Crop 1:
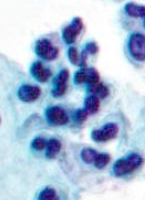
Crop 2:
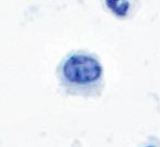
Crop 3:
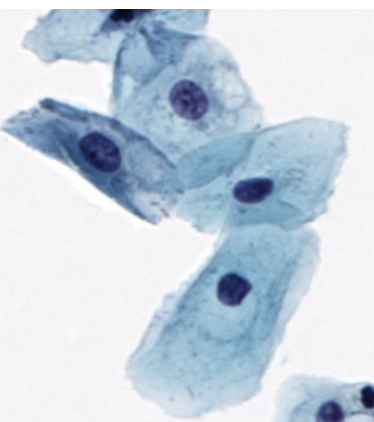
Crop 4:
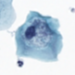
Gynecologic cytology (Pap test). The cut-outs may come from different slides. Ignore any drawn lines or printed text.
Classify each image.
Crop 1: polymorphonuclear neutrophil(s)
Crop 2: histiocyte(s)
Crop 3: intermediate squamous cell(s)
Crop 4: low-grade squamous intraepithelial lesion (LSIL)